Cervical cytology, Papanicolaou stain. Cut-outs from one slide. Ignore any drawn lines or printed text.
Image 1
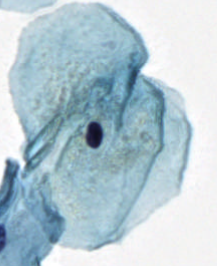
Finding: intermediate squamous cell(s)
Category: normal cellular component
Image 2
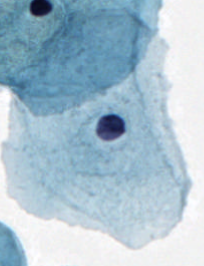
Finding: intermediate squamous cell(s)
Category: normal cellular component
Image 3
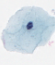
Finding: intermediate squamous cell(s)
Category: normal cellular component